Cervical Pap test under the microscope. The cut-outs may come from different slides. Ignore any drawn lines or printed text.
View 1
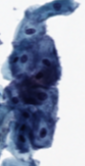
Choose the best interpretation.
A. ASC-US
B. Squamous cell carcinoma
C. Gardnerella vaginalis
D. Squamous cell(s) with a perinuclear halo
C. Gardnerella vaginalis
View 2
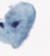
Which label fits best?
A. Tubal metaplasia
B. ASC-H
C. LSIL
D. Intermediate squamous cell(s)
D. Intermediate squamous cell(s)
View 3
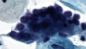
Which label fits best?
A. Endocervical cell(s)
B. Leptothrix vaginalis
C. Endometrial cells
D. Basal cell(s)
A. Endocervical cell(s)